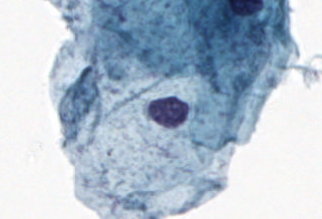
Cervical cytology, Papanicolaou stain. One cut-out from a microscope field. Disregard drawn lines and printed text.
{"finding": "intermediate squamous cell(s)", "category": "normal cellular component"}